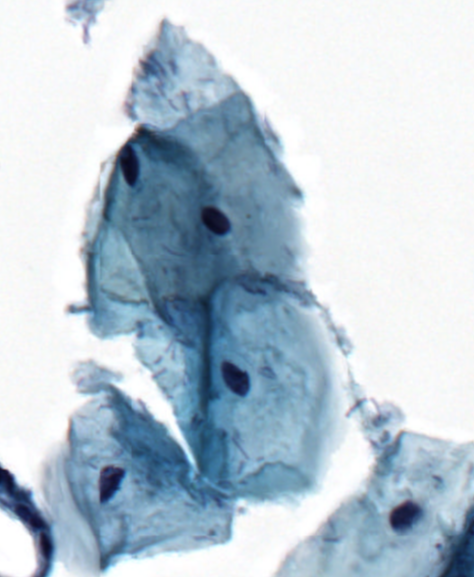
Pap test, light microscopy.
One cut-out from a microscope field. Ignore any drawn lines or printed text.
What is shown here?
Read as intermediate squamous cell(s).